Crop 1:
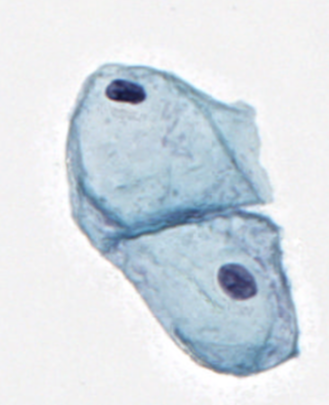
Pap test, light microscopy.
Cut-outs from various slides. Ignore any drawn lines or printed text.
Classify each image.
Read as intermediate squamous cell(s).
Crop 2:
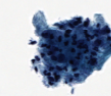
Read as neutrophil(s).
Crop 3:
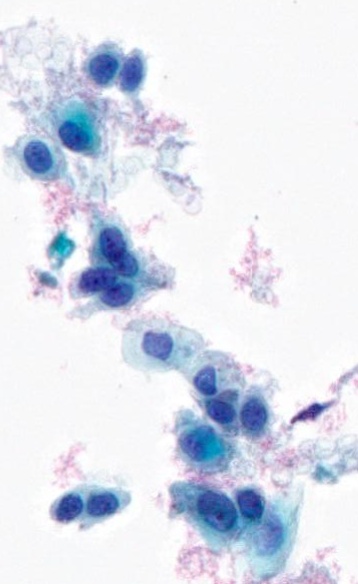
This shows high-grade squamous intraepithelial lesion (HSIL).